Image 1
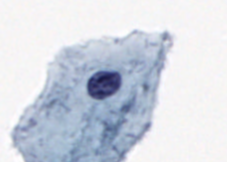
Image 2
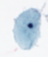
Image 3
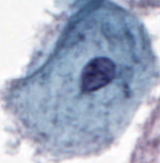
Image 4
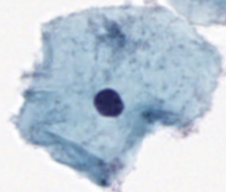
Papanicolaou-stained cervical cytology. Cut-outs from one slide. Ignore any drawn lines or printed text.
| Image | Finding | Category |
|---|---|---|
| 1 | intermediate squamous cell(s) | normal cellular component |
| 2 | superficial squamous cell(s) | normal cellular component |
| 3 | intermediate squamous cell(s) | normal cellular component |
| 4 | superficial squamous cell(s) | normal cellular component |